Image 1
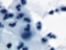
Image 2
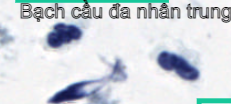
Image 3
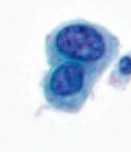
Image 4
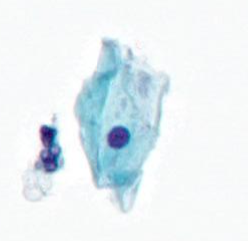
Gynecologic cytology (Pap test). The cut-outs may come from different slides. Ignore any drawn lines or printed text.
Image 1: squamous metaplasia
Image 2: neutrophil(s)
Image 3: atypical squamous cells, cannot exclude HSIL (ASC-H)
Image 4: intermediate squamous cell(s)